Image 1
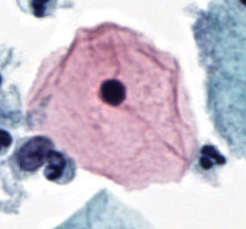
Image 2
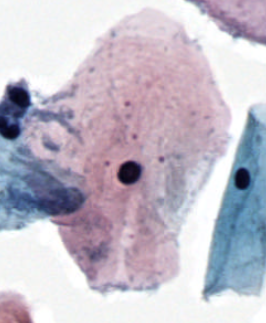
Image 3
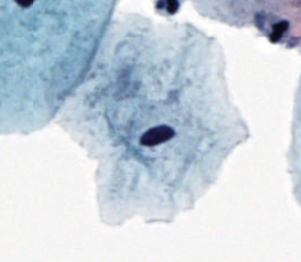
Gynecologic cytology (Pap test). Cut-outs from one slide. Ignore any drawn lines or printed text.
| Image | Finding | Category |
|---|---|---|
| 1 | superficial squamous cell(s) | normal cellular component |
| 2 | superficial squamous cell(s) | normal cellular component |
| 3 | intermediate squamous cell(s) | normal cellular component |